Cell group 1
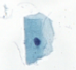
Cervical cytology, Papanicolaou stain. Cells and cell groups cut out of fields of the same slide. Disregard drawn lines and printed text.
The finding here is intermediate squamous cell(s).
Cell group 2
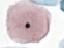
Superficial squamous cell(s).
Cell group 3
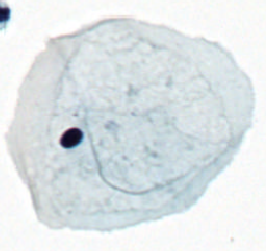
This shows superficial squamous cell(s).
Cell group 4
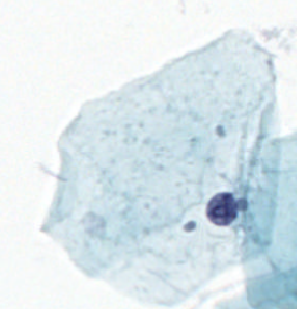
This shows superficial squamous cell(s).
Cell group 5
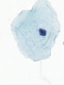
Intermediate squamous cell(s). Category: normal cellular component.
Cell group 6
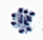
The finding here is neutrophil(s).